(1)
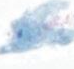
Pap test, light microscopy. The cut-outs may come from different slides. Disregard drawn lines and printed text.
Finding: Trichomonas vaginalis
Category: organism
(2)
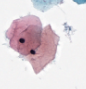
Finding: superficial squamous cell(s)
Category: normal cellular component
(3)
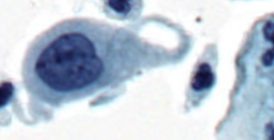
Finding: atypical squamous cells, cannot exclude HSIL (ASC-H)
Category: epithelial cell abnormality, squamous
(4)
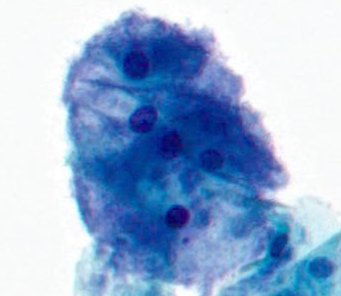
Finding: Gardnerella vaginalis
Category: organism
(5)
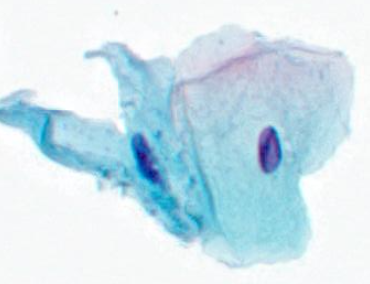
Finding: intermediate squamous cell(s)
Category: normal cellular component
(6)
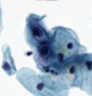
Finding: LSIL
Category: epithelial cell abnormality, squamous
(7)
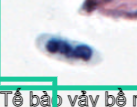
Finding: neutrophil(s)
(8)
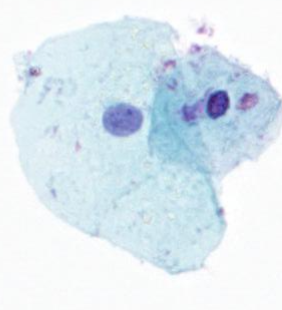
Finding: intermediate squamous cell(s)
Category: normal cellular component